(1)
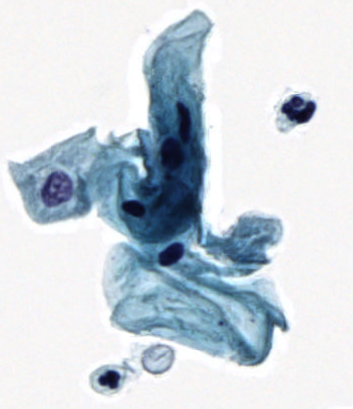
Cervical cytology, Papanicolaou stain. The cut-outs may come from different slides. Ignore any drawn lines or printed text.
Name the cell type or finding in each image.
The finding here is intermediate squamous cell(s).
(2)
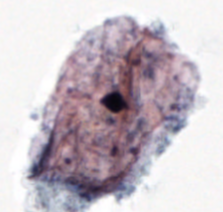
Superficial squamous cell(s). Category: normal cellular component.
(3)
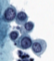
Seen here: HSIL (category: epithelial cell abnormality, squamous).
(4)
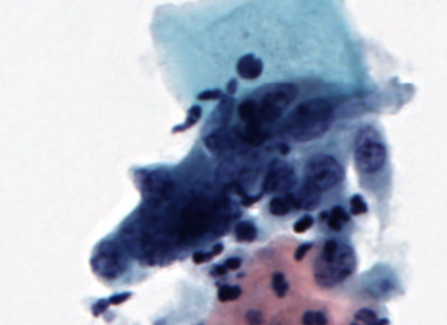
Endocervical glandular cell(s). Category: normal cellular component.
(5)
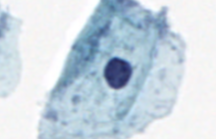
Read as intermediate squamous cell(s).
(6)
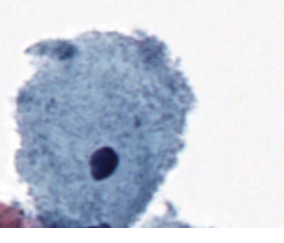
Interpretation: Gardnerella vaginalis.